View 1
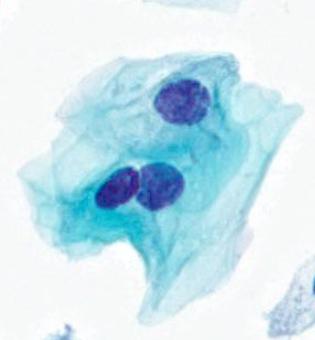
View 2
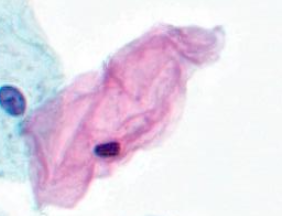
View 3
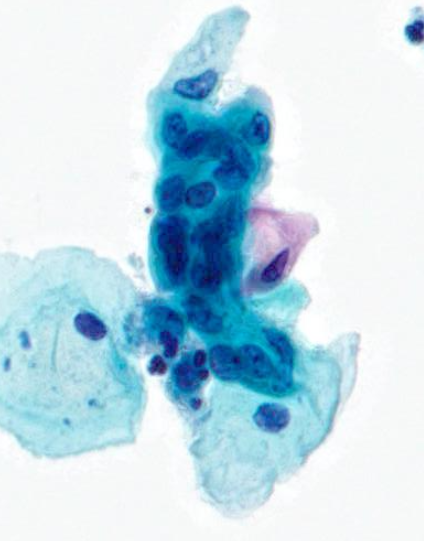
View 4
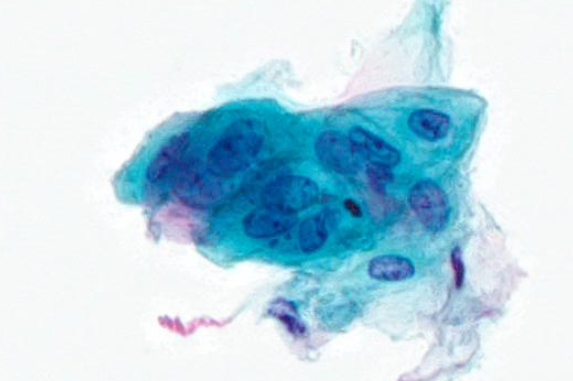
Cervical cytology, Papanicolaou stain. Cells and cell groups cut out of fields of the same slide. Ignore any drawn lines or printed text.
View 1: LSIL
View 2: superficial squamous cell(s)
View 3: ASC-US
View 4: squamous cell(s) with repair